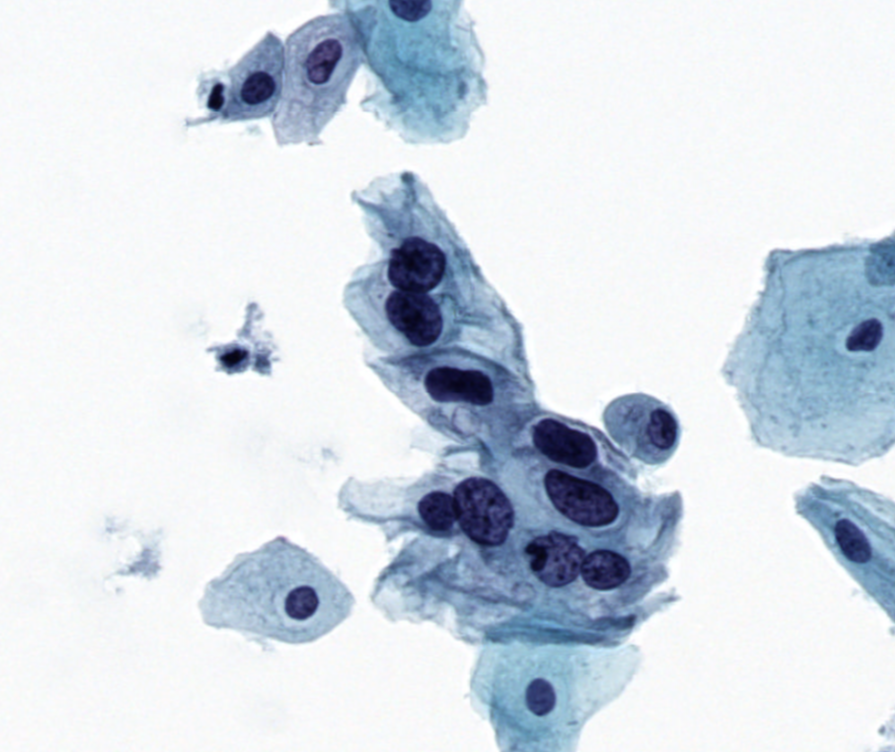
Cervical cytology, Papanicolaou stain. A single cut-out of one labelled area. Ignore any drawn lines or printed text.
Read as high-grade squamous intraepithelial lesion (HSIL).